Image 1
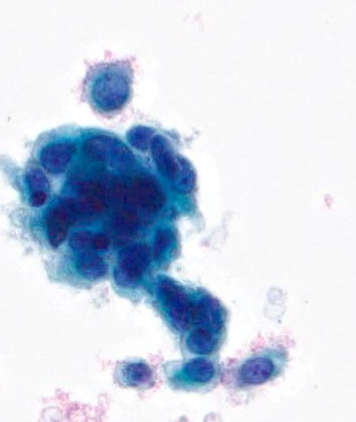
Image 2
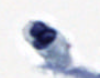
Gynecologic cytology (Pap test).
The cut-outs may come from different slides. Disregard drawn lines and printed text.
Image 1: high-grade squamous intraepithelial lesion (HSIL)
Image 2: polymorphonuclear neutrophil(s)